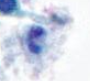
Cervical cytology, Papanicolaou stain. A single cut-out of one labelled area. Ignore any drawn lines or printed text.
Finding: polymorphonuclear neutrophil(s)